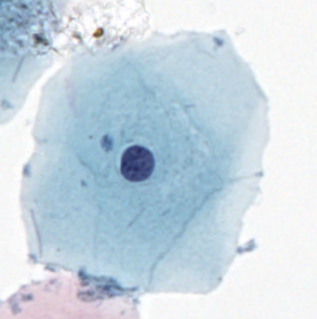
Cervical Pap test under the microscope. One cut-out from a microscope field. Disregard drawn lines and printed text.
Finding: intermediate squamous cell(s)
Category: normal cellular component